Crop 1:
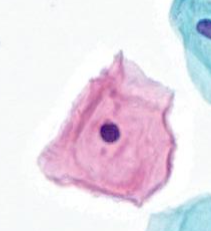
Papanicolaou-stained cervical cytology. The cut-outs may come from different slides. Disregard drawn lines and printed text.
Finding: superficial squamous cell(s)
Category: normal cellular component
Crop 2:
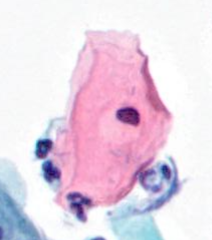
Finding: superficial squamous cell(s)
Category: normal cellular component
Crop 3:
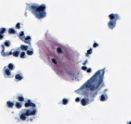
Finding: squamous cell(s) with a perinuclear halo
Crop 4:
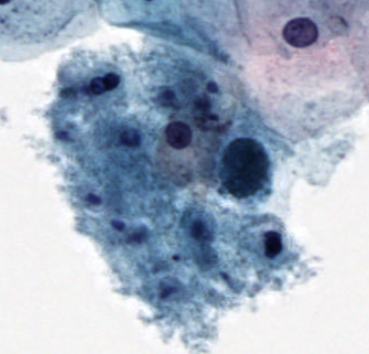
Finding: shift in flora suggestive of bacterial vaginosis
Category: organism